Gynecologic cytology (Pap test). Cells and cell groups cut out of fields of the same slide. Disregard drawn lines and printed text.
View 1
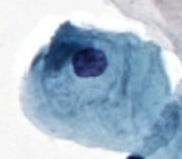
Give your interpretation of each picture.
Interpretation: intermediate squamous cell(s).
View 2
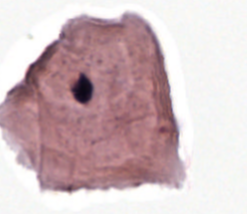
Read as superficial squamous cell(s).
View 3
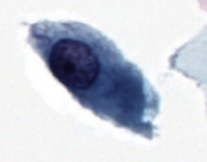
Seen here: atypical glandular cells, favor neoplastic (AGC-FN) (category: epithelial cell abnormality, glandular).
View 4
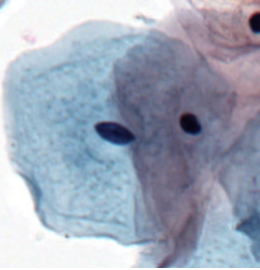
Intermediate squamous cell(s). Category: normal cellular component.
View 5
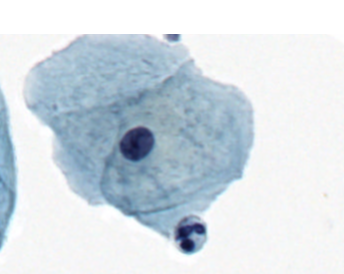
Interpretation: intermediate squamous cell(s).
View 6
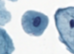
Read as squamous metaplasia.
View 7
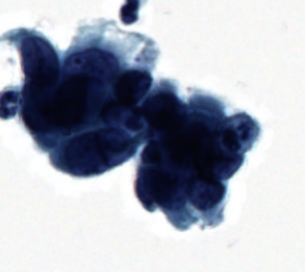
This shows adenocarcinoma in situ (AIS).
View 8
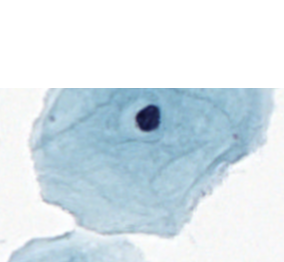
Read as intermediate squamous cell(s).